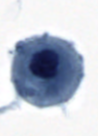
Pap test, light microscopy.
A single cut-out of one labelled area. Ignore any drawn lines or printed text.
Interpretation: squamous metaplasia.